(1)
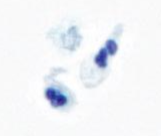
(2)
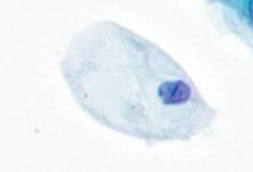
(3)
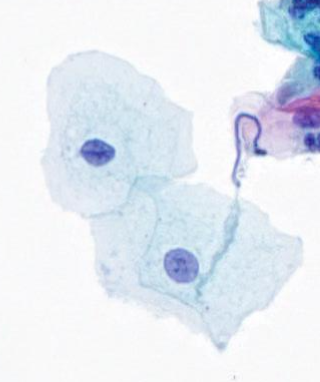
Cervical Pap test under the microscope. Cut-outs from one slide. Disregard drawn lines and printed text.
Image 1: polymorphonuclear neutrophil(s)
Image 2: intermediate squamous cell(s)
Image 3: intermediate squamous cell(s)